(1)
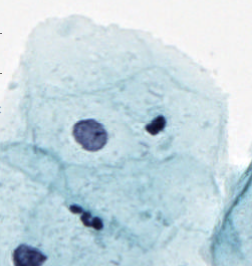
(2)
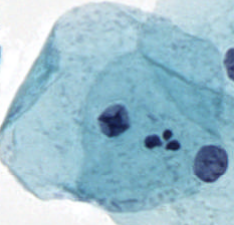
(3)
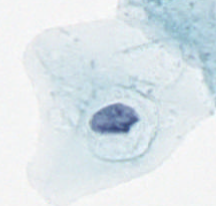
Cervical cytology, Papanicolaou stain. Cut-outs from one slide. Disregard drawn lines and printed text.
{"image_1": "intermediate squamous cell(s)", "image_2": "intermediate squamous cell(s)", "image_3": "intermediate squamous cell(s)"}